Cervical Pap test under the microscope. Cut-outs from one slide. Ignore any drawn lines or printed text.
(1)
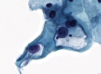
Finding: LSIL
Category: epithelial cell abnormality, squamous
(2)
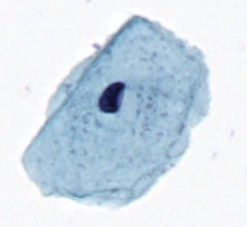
Finding: intermediate squamous cell(s)
Category: normal cellular component
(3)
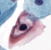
Finding: LSIL
Category: epithelial cell abnormality, squamous
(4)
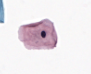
Finding: superficial squamous cell(s)
Category: normal cellular component
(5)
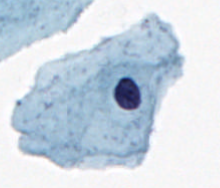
Finding: intermediate squamous cell(s)
Category: normal cellular component
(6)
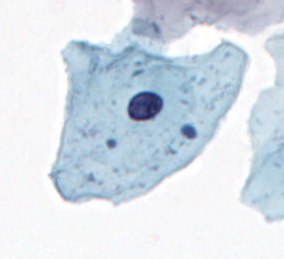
Finding: intermediate squamous cell(s)
Category: normal cellular component